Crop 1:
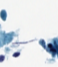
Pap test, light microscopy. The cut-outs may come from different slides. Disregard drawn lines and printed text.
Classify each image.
Fungal organisms morphologically consistent with Candida spp.
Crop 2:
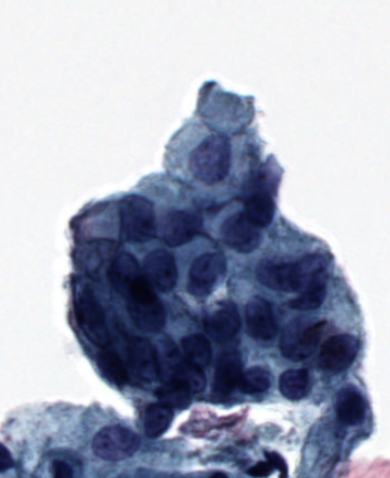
Endocervical cell(s). Category: normal cellular component.
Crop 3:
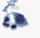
ASC-US.
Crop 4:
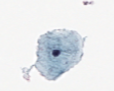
This shows intermediate squamous cell(s).
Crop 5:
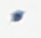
Trichomonas vaginalis.